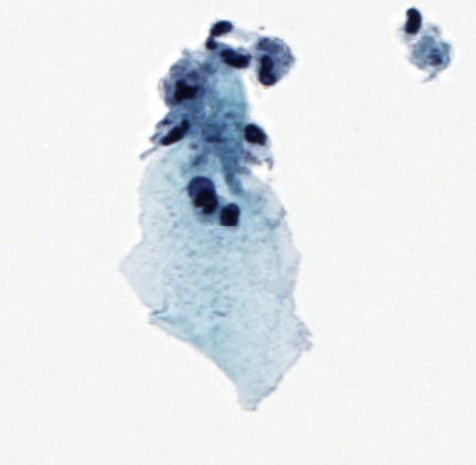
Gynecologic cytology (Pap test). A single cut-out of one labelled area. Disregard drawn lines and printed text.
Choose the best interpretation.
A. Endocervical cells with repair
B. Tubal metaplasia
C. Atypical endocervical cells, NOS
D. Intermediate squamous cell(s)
D. Intermediate squamous cell(s)